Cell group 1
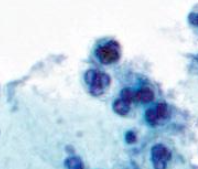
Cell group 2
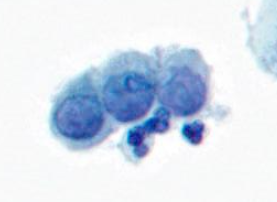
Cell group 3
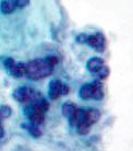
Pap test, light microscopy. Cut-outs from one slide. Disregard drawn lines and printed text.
Cell group 1: polymorphonuclear neutrophil(s)
Cell group 2: endocervical cell(s)
Cell group 3: polymorphonuclear neutrophil(s)